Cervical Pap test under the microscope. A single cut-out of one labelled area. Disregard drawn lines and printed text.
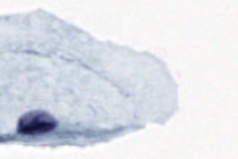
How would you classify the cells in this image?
Interpretation: intermediate squamous cell(s).